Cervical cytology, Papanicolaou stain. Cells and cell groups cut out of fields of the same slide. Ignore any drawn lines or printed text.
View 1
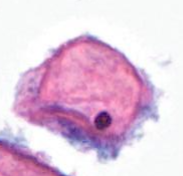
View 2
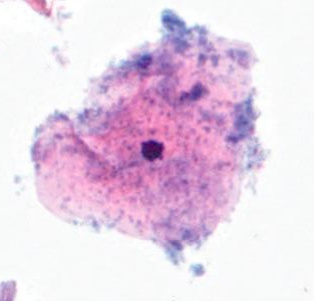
View 1: Gardnerella vaginalis
View 2: Gardnerella vaginalis